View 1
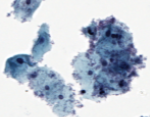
Cervical cytology, Papanicolaou stain.
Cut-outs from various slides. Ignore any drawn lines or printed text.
{"finding": "Gardnerella vaginalis", "category": "organism"}
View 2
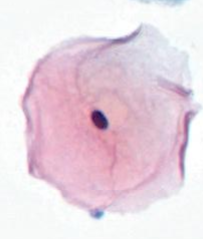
{"finding": "superficial squamous cell(s)", "category": "normal cellular component"}
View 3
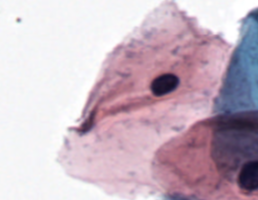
{"finding": "superficial squamous cell(s)", "category": "normal cellular component"}
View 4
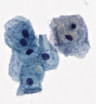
{"finding": "squamous cell(s) with repair", "category": "non-neoplastic finding"}